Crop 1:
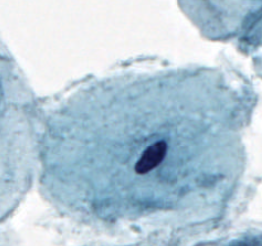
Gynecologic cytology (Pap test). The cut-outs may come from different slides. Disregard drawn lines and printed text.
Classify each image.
Gardnerella vaginalis (shift in flora suggestive of bacterial vaginosis).
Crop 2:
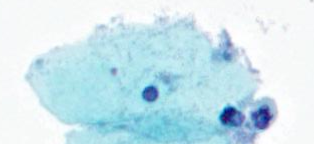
The finding here is superficial squamous cell(s).
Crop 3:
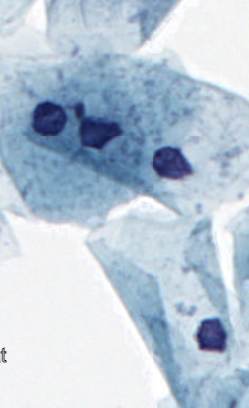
Intermediate squamous cell(s).
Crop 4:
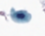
Read as squamous metaplasia.
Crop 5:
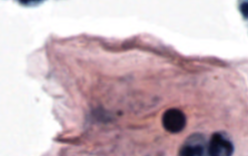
Read as superficial squamous cell(s).
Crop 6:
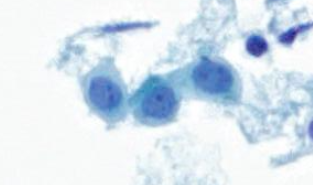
Parabasal cell(s).